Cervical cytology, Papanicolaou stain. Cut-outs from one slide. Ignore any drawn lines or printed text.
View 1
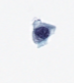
Atypical squamous cells, cannot exclude HSIL (ASC-H). Category: epithelial cell abnormality, squamous.
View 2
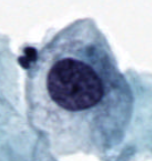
The finding here is ASC-US.
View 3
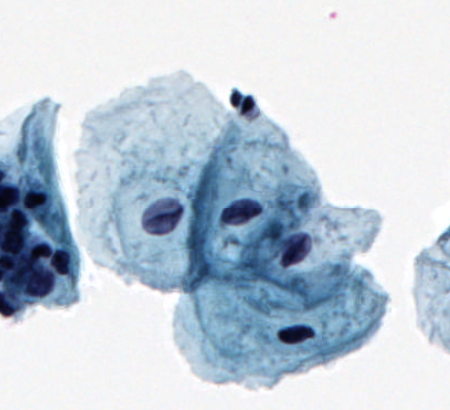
Interpretation: intermediate squamous cell(s).
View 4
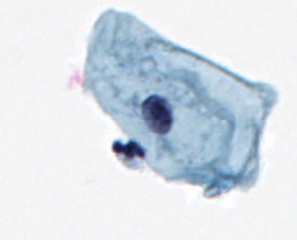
Read as intermediate squamous cell(s).
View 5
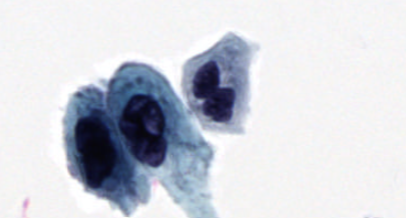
The finding here is HSIL.